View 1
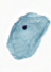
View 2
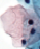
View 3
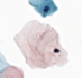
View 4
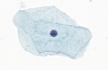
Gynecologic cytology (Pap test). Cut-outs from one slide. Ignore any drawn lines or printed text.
View 1: superficial squamous cell(s)
View 2: superficial squamous cell(s)
View 3: superficial squamous cell(s)
View 4: superficial squamous cell(s)